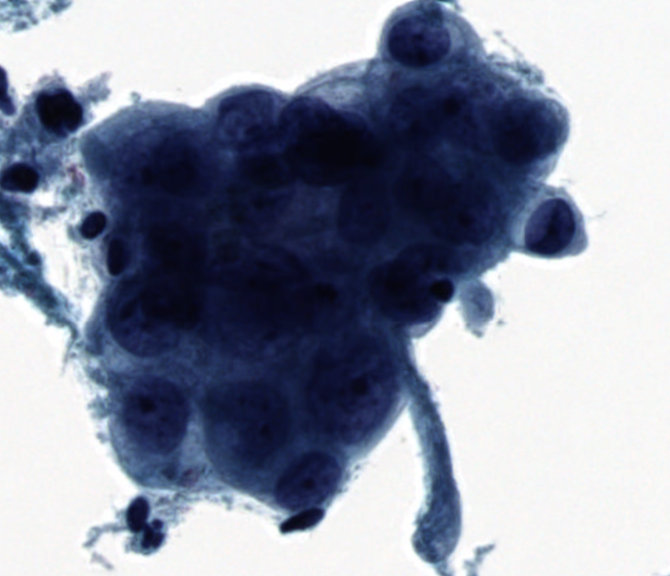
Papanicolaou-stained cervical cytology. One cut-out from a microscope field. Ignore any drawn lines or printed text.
Interpretation: adenocarcinoma in situ.